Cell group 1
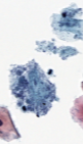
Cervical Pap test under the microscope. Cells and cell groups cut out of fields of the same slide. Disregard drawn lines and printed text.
This shows Gardnerella vaginalis (shift in flora suggestive of bacterial vaginosis).
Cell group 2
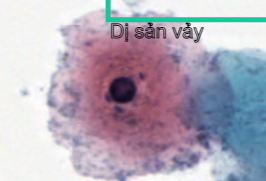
Seen here: Gardnerella vaginalis (shift in flora suggestive of bacterial vaginosis) (category: organism).
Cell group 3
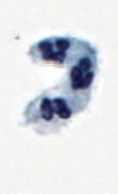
Read as polymorphonuclear neutrophil(s).
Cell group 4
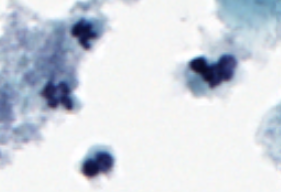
Interpretation: polymorphonuclear neutrophil(s).
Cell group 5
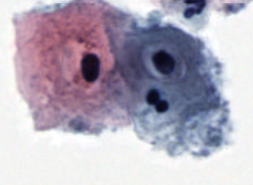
Seen here: Gardnerella vaginalis (shift in flora suggestive of bacterial vaginosis) (category: organism).
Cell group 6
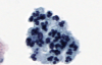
The finding here is polymorphonuclear neutrophil(s).
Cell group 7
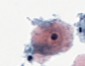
Interpretation: Gardnerella vaginalis (shift in flora suggestive of bacterial vaginosis).
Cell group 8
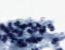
Interpretation: polymorphonuclear neutrophil(s).